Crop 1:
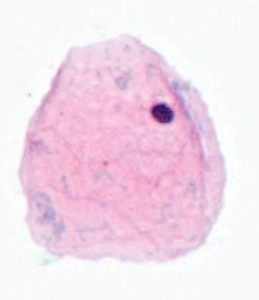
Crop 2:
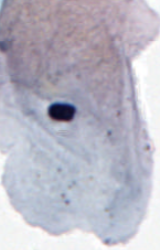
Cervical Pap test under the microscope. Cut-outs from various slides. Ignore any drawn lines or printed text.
Crop 1: superficial squamous cell(s)
Crop 2: superficial squamous cell(s)